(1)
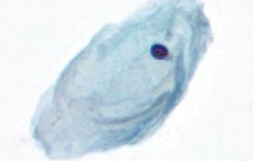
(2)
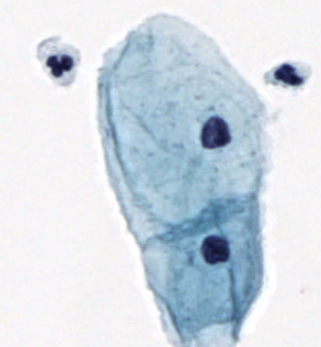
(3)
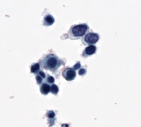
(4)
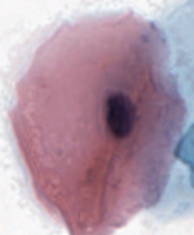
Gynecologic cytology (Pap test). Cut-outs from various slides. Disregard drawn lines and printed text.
Image 1: superficial squamous cell(s)
Image 2: intermediate squamous cell(s)
Image 3: HSIL
Image 4: superficial squamous cell(s)